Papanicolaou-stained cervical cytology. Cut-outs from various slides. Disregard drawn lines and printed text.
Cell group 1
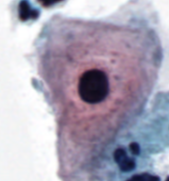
{"finding": "superficial squamous cell(s)", "category": "normal cellular component"}
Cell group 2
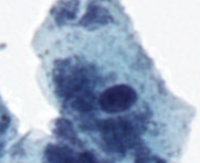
{"finding": "intermediate squamous cell(s)", "category": "normal cellular component"}
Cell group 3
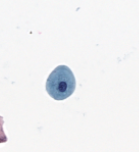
{"finding": "parabasal cell(s)", "category": "normal cellular component"}
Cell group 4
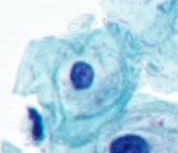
{"finding": "ASC-US", "category": "epithelial cell abnormality, squamous"}
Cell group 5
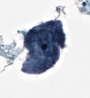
{"finding": "Gardnerella vaginalis", "category": "organism"}
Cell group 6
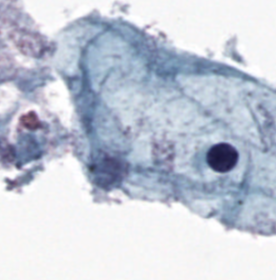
{"finding": "intermediate squamous cell(s)", "category": "normal cellular component"}
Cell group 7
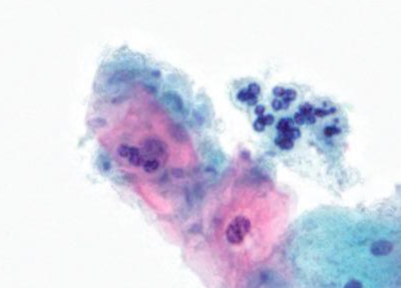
{"finding": "Trichomonas vaginalis", "category": "organism"}
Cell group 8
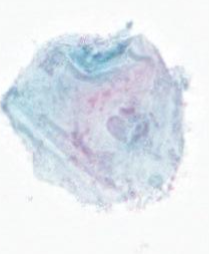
{"finding": "intermediate squamous cell(s)", "category": "normal cellular component"}